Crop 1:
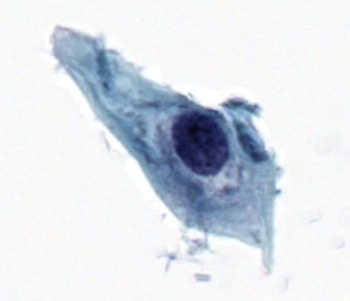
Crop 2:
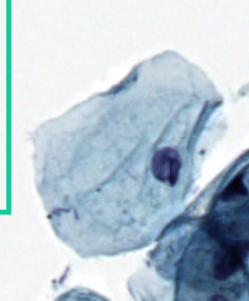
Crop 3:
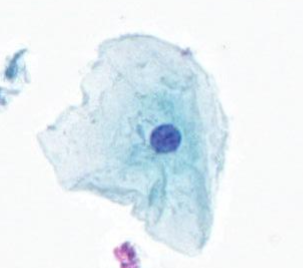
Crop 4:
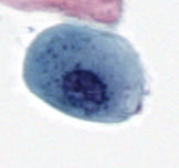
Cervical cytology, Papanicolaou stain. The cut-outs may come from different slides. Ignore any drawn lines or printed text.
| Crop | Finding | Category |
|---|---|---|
| 1 | atypical squamous cells, cannot exclude HSIL (ASC-H) | epithelial cell abnormality, squamous |
| 2 | intermediate squamous cell(s) | normal cellular component |
| 3 | intermediate squamous cell(s) | normal cellular component |
| 4 | parabasal cell(s) | normal cellular component |